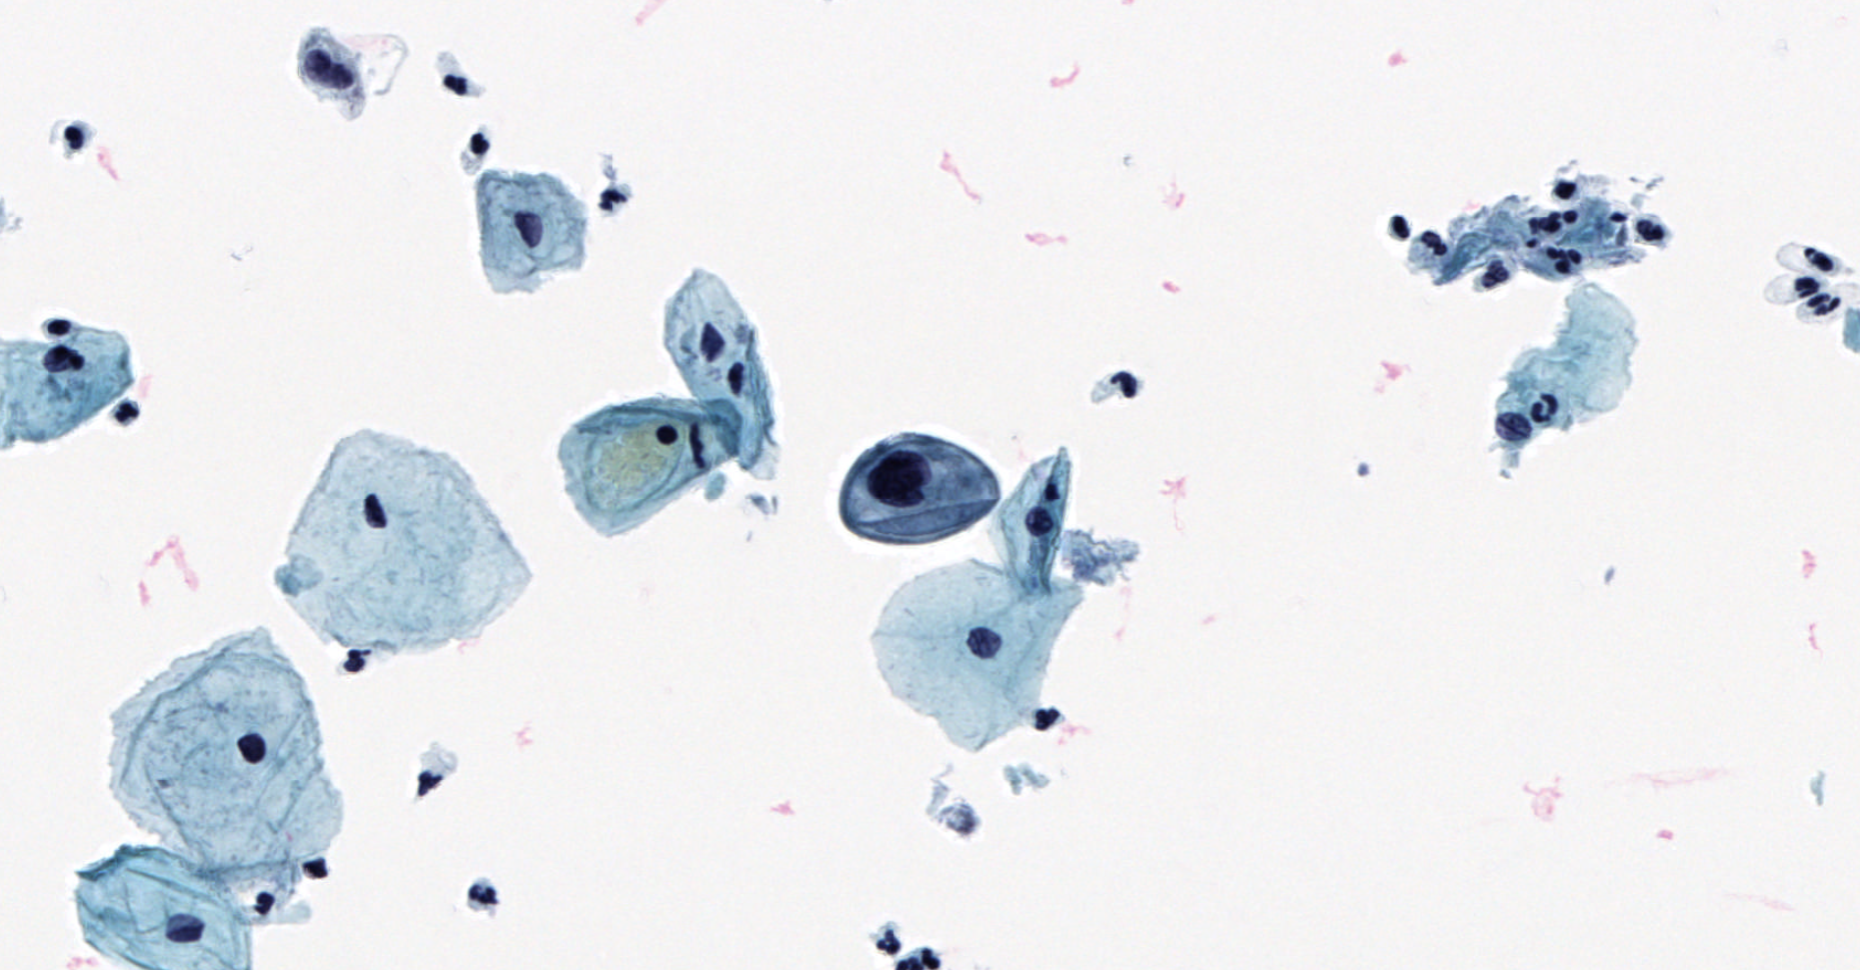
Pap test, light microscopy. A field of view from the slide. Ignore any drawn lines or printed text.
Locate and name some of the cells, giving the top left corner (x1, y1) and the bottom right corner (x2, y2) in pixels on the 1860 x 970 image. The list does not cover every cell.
Intermediate squamous cell(s) at x1=0, y1=281, x2=179, y2=515
Intermediate squamous cell(s) at x1=63, y1=624, x2=358, y2=970
Intermediate squamous cell(s) at x1=260, y1=386, x2=610, y2=692
Intermediate squamous cell(s) at x1=446, y1=143, x2=677, y2=294
Atypical squamous cells, cannot exclude HSIL (ASC-H) at x1=793, y1=379, x2=1049, y2=569
Intermediate squamous cell(s) at x1=833, y1=552, x2=1143, y2=796